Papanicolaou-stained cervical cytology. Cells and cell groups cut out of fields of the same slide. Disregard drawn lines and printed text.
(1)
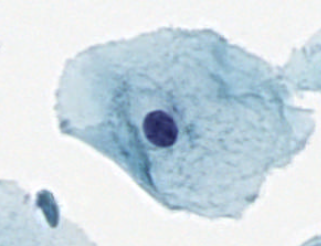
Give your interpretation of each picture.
The finding here is intermediate squamous cell(s).
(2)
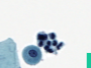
Read as polymorphonuclear neutrophil(s).